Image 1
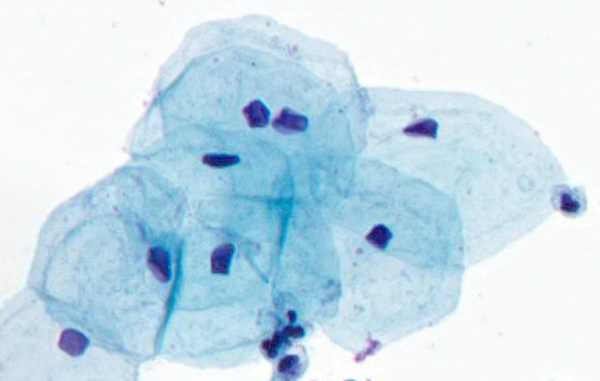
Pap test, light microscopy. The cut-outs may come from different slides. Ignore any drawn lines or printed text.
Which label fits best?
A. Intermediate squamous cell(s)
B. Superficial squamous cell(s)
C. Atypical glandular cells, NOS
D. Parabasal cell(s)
A. Intermediate squamous cell(s)
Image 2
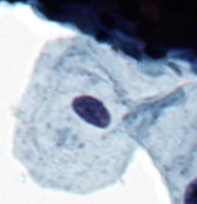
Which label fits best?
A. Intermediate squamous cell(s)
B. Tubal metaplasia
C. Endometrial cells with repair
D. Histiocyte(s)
A. Intermediate squamous cell(s)
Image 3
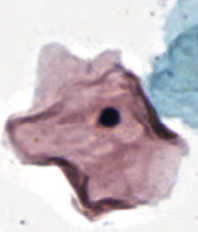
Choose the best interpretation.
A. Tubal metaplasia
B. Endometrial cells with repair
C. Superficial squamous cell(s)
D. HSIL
C. Superficial squamous cell(s)